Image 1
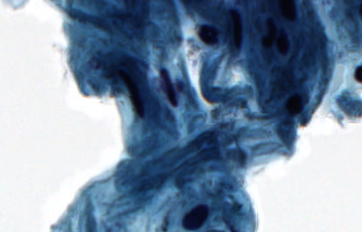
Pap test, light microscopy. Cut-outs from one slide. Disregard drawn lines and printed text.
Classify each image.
Seen here: intermediate squamous cell(s) (category: normal cellular component).
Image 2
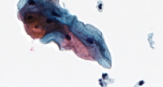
Read as superficial squamous cell(s).
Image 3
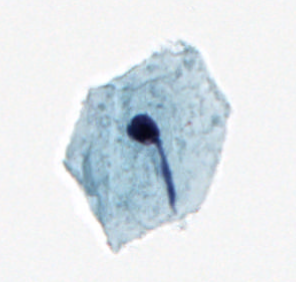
The finding here is superficial squamous cell(s).
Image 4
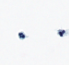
This shows polymorphonuclear neutrophil(s).